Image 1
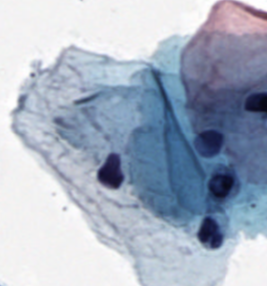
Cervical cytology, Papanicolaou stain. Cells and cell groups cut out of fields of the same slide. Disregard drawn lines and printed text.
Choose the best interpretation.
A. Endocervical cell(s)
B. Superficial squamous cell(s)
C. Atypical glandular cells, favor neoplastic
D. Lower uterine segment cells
B. Superficial squamous cell(s)
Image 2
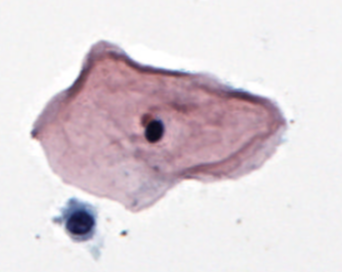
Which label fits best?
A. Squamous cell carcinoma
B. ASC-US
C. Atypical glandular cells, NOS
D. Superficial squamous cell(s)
D. Superficial squamous cell(s)
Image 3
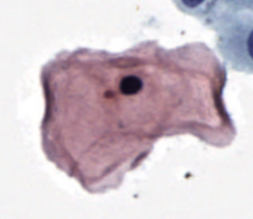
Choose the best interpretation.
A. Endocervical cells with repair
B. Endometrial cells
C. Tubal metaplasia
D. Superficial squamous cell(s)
D. Superficial squamous cell(s)